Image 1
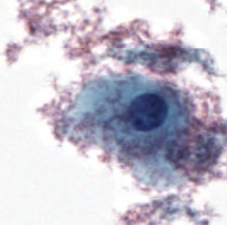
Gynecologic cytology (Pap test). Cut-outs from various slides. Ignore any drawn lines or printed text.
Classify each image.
Intermediate squamous cell(s). Category: normal cellular component.
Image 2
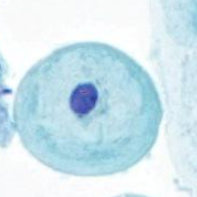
Intermediate squamous cell(s). Category: normal cellular component.
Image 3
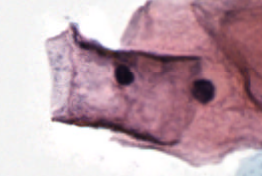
Seen here: superficial squamous cell(s) (category: normal cellular component).
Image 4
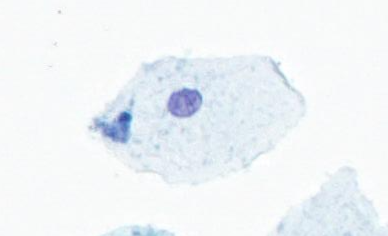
Intermediate squamous cell(s). Category: normal cellular component.